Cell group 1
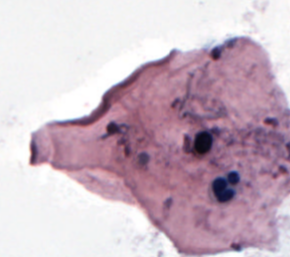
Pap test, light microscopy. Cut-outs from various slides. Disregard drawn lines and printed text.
Finding: superficial squamous cell(s)
Category: normal cellular component
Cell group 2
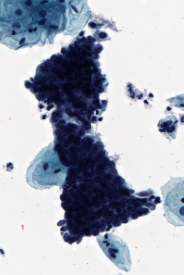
Finding: atypical glandular cells, favor neoplastic
Category: epithelial cell abnormality, glandular
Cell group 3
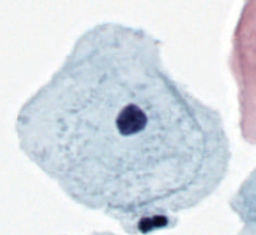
Finding: intermediate squamous cell(s)
Category: normal cellular component
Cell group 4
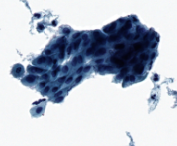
Finding: parabasal cell(s)
Category: normal cellular component
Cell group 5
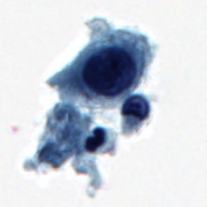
Finding: ASC-US
Category: epithelial cell abnormality, squamous
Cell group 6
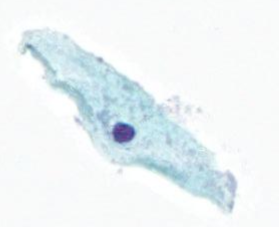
Finding: superficial squamous cell(s)
Category: normal cellular component
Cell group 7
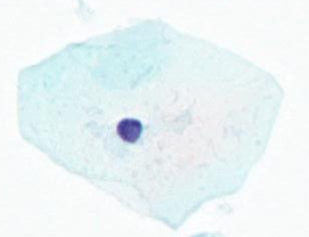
Finding: superficial squamous cell(s)
Category: normal cellular component
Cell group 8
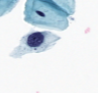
Finding: ASC-US
Category: epithelial cell abnormality, squamous